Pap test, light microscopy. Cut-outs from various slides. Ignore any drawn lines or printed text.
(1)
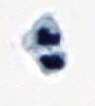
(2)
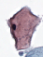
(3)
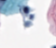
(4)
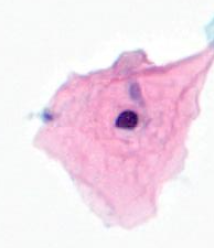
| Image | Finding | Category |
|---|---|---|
| 1 | polymorphonuclear neutrophil(s) | - |
| 2 | superficial squamous cell(s) | normal cellular component |
| 3 | Trichomonas vaginalis | organism |
| 4 | superficial squamous cell(s) | normal cellular component |